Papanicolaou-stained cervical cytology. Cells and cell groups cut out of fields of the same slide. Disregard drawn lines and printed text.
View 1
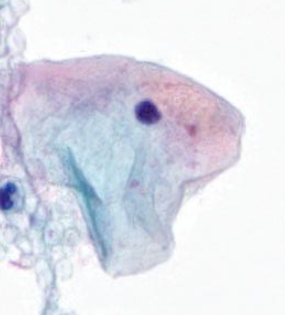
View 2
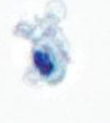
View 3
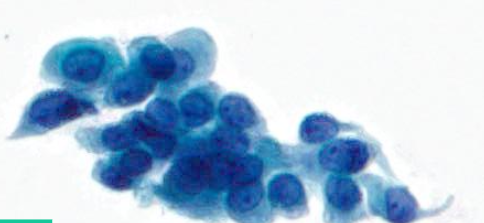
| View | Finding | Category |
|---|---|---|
| 1 | superficial squamous cell(s) | normal cellular component |
| 2 | neutrophil(s) | - |
| 3 | squamous metaplasia | non-neoplastic finding |